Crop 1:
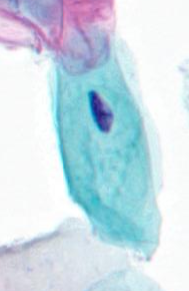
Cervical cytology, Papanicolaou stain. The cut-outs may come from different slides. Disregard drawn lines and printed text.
{"finding": "superficial squamous cell(s)", "category": "normal cellular component"}
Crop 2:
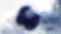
{"finding": "neutrophil(s)"}
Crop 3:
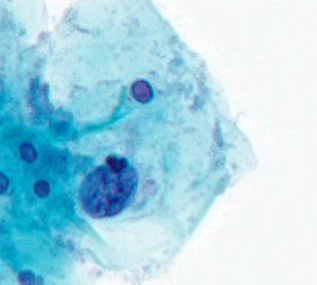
{"finding": "ASC-US", "category": "epithelial cell abnormality, squamous"}
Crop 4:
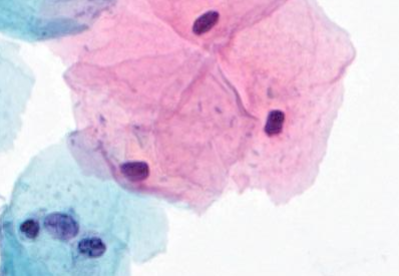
{"finding": "superficial squamous cell(s)", "category": "normal cellular component"}